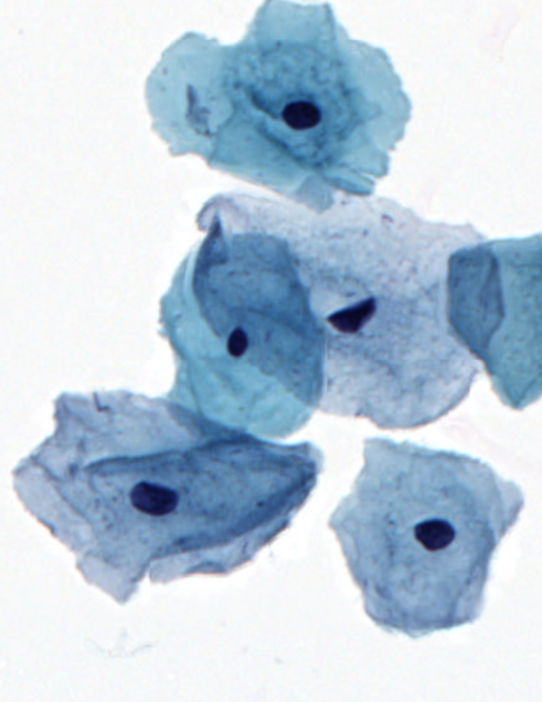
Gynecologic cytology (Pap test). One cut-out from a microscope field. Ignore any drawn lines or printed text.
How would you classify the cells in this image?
Interpretation: intermediate squamous cell(s).